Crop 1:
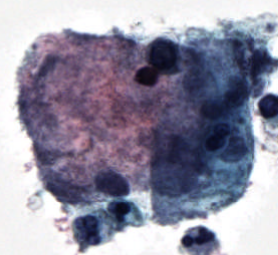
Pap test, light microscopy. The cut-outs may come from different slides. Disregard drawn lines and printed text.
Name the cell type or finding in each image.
Read as Gardnerella vaginalis (shift in flora suggestive of bacterial vaginosis).
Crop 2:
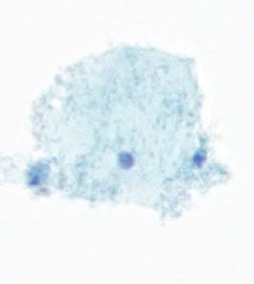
This shows Trichomonas vaginalis.
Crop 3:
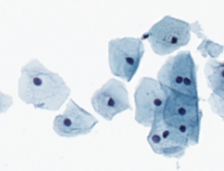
Interpretation: superficial squamous cell(s).
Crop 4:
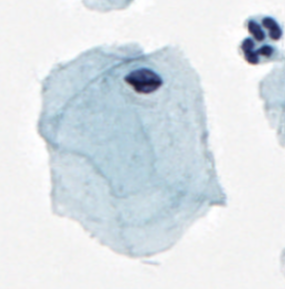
Seen here: intermediate squamous cell(s) (category: normal cellular component).
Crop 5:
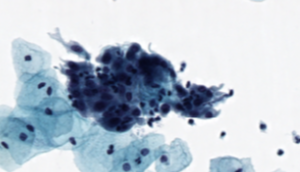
Endocervical cell(s).